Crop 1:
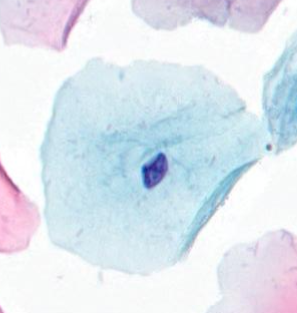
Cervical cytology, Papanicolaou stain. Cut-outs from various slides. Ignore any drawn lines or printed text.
Finding: intermediate squamous cell(s)
Category: normal cellular component
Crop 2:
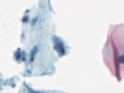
Finding: Trichomonas vaginalis
Category: organism